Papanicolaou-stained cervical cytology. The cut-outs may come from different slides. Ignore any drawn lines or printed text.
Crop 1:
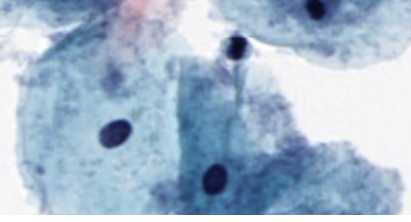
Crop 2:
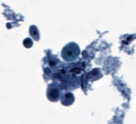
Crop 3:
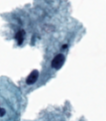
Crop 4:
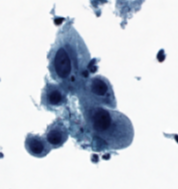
Crop 1: intermediate squamous cell(s)
Crop 2: parabasal cell(s)
Crop 3: atypical glandular cells, NOS
Crop 4: atypical glandular cells, favor neoplastic